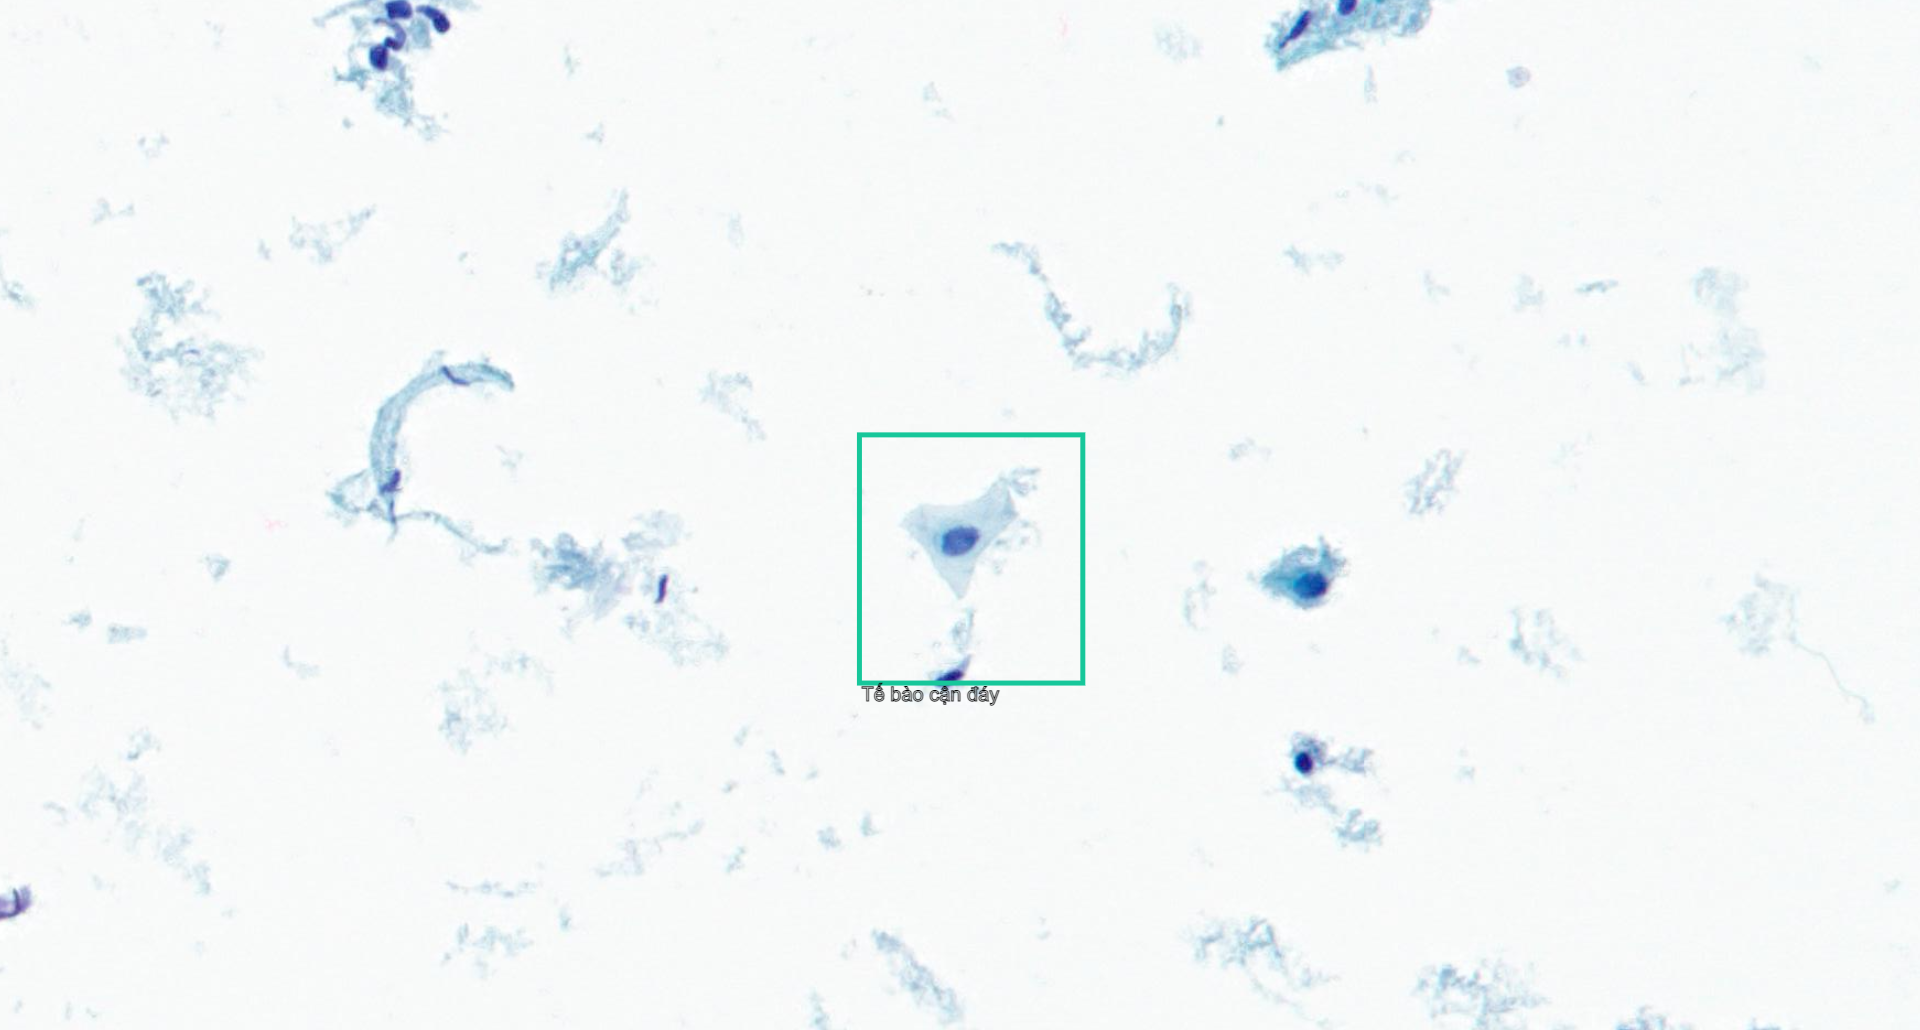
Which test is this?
Papanicolaou-stained cervical cytology.
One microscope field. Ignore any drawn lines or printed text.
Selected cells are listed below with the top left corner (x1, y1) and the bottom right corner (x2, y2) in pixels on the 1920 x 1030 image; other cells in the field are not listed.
Squamous metaplasia at x1=859, y1=435, x2=1083, y2=683
Parabasal cell(s) at x1=1164, y1=451, x2=1378, y2=697